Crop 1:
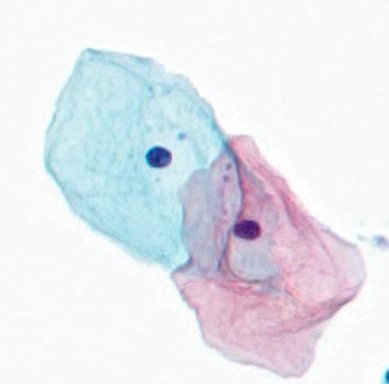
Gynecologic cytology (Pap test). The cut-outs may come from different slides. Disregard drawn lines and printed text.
Read as superficial squamous cell(s).
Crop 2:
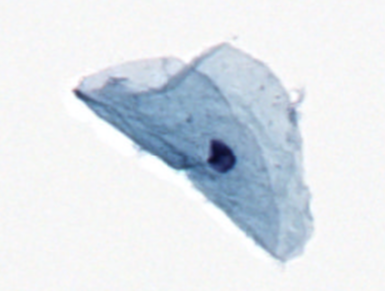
This shows superficial squamous cell(s).
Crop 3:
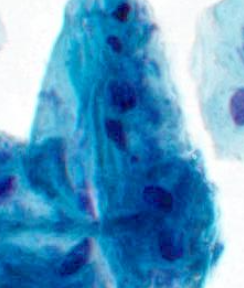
Interpretation: superficial squamous cell(s).
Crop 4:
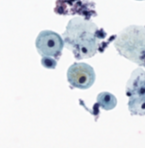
This shows parabasal cell(s).
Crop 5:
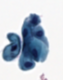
Squamous metaplasia. Category: non-neoplastic finding.